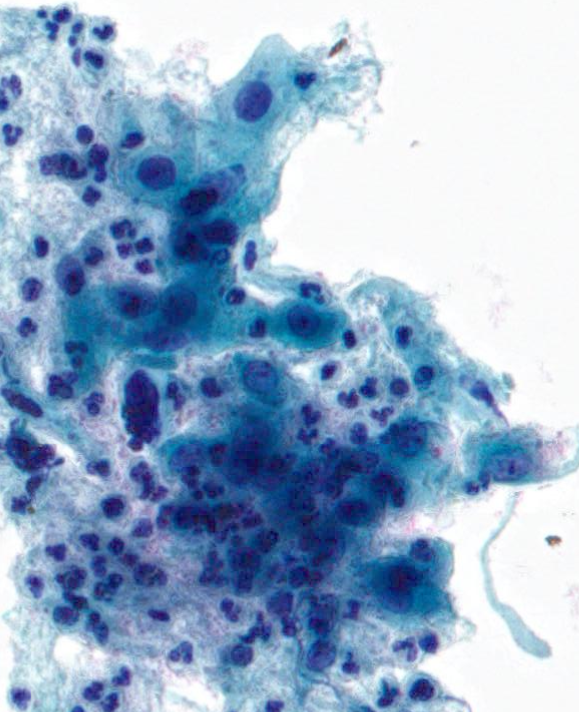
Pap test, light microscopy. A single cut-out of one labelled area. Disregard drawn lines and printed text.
Read as squamous cell carcinoma.